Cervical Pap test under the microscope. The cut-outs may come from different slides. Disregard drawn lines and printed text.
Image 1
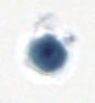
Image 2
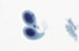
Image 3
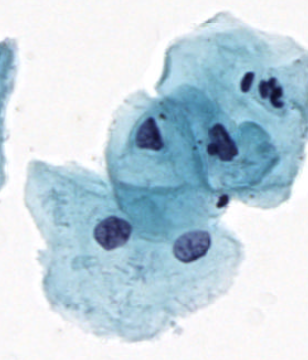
Image 1: Trichomonas vaginalis
Image 2: ASC-H
Image 3: intermediate squamous cell(s)